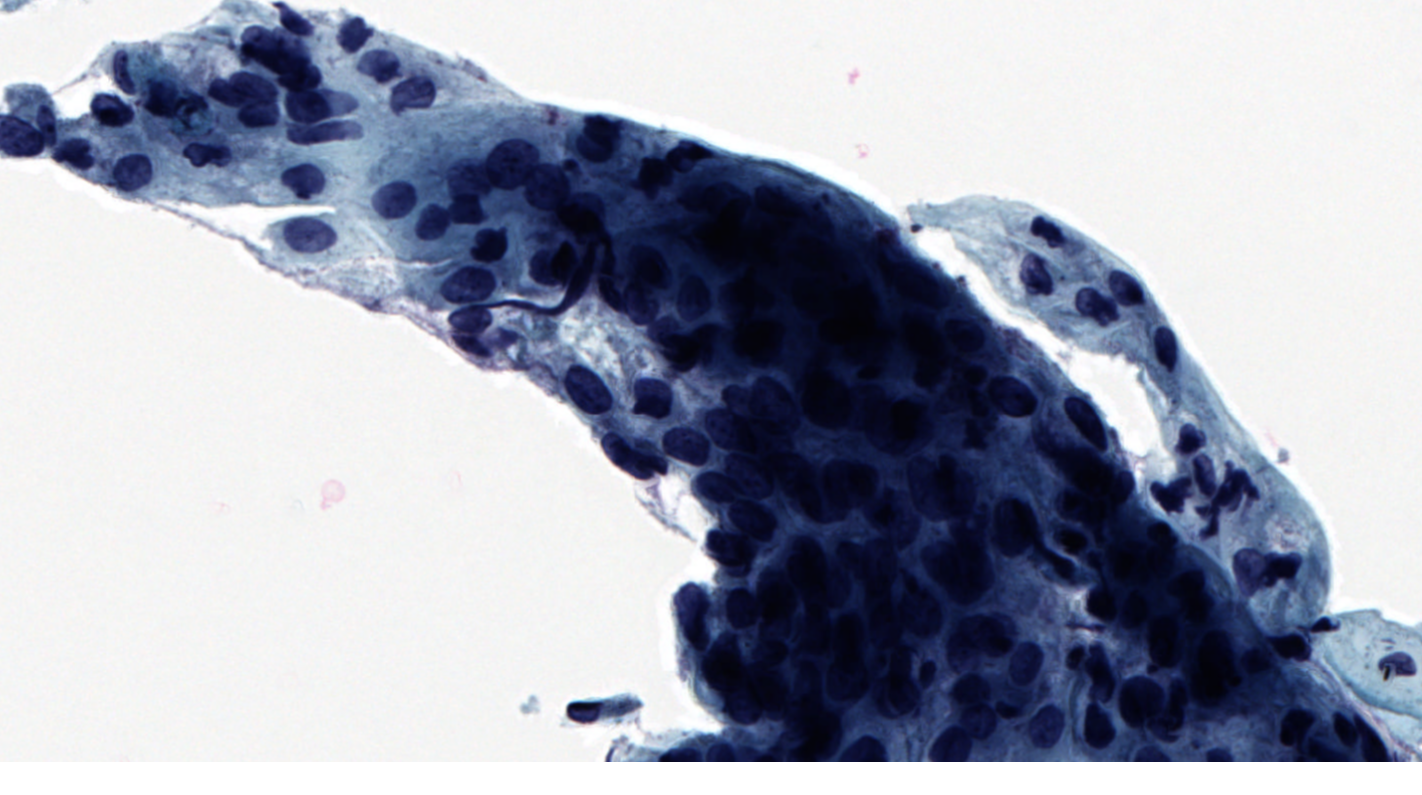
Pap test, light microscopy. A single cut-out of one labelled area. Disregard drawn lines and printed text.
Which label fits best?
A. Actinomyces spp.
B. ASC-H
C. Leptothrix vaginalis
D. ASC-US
B. ASC-H